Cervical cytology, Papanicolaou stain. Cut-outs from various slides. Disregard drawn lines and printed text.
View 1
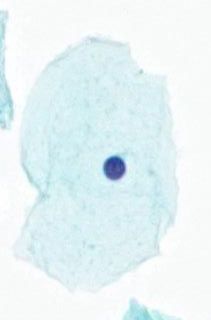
The finding here is superficial squamous cell(s).
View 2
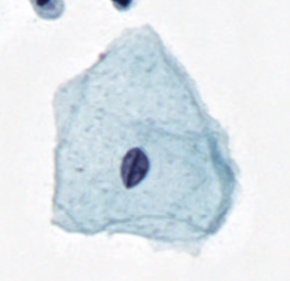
Seen here: intermediate squamous cell(s) (category: normal cellular component).
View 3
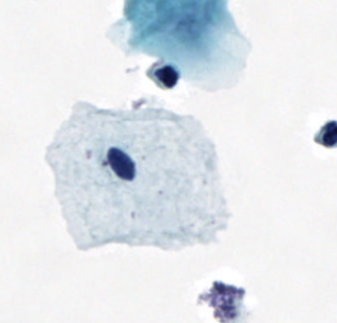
Read as intermediate squamous cell(s).